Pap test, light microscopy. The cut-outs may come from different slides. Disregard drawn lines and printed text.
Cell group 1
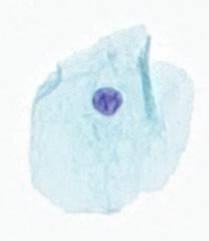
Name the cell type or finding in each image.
Intermediate squamous cell(s).
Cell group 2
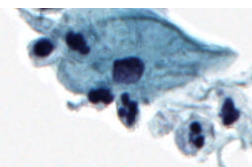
Intermediate squamous cell(s). Category: normal cellular component.
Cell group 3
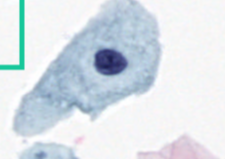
Intermediate squamous cell(s). Category: normal cellular component.
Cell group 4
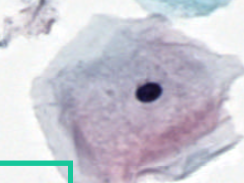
Read as superficial squamous cell(s).